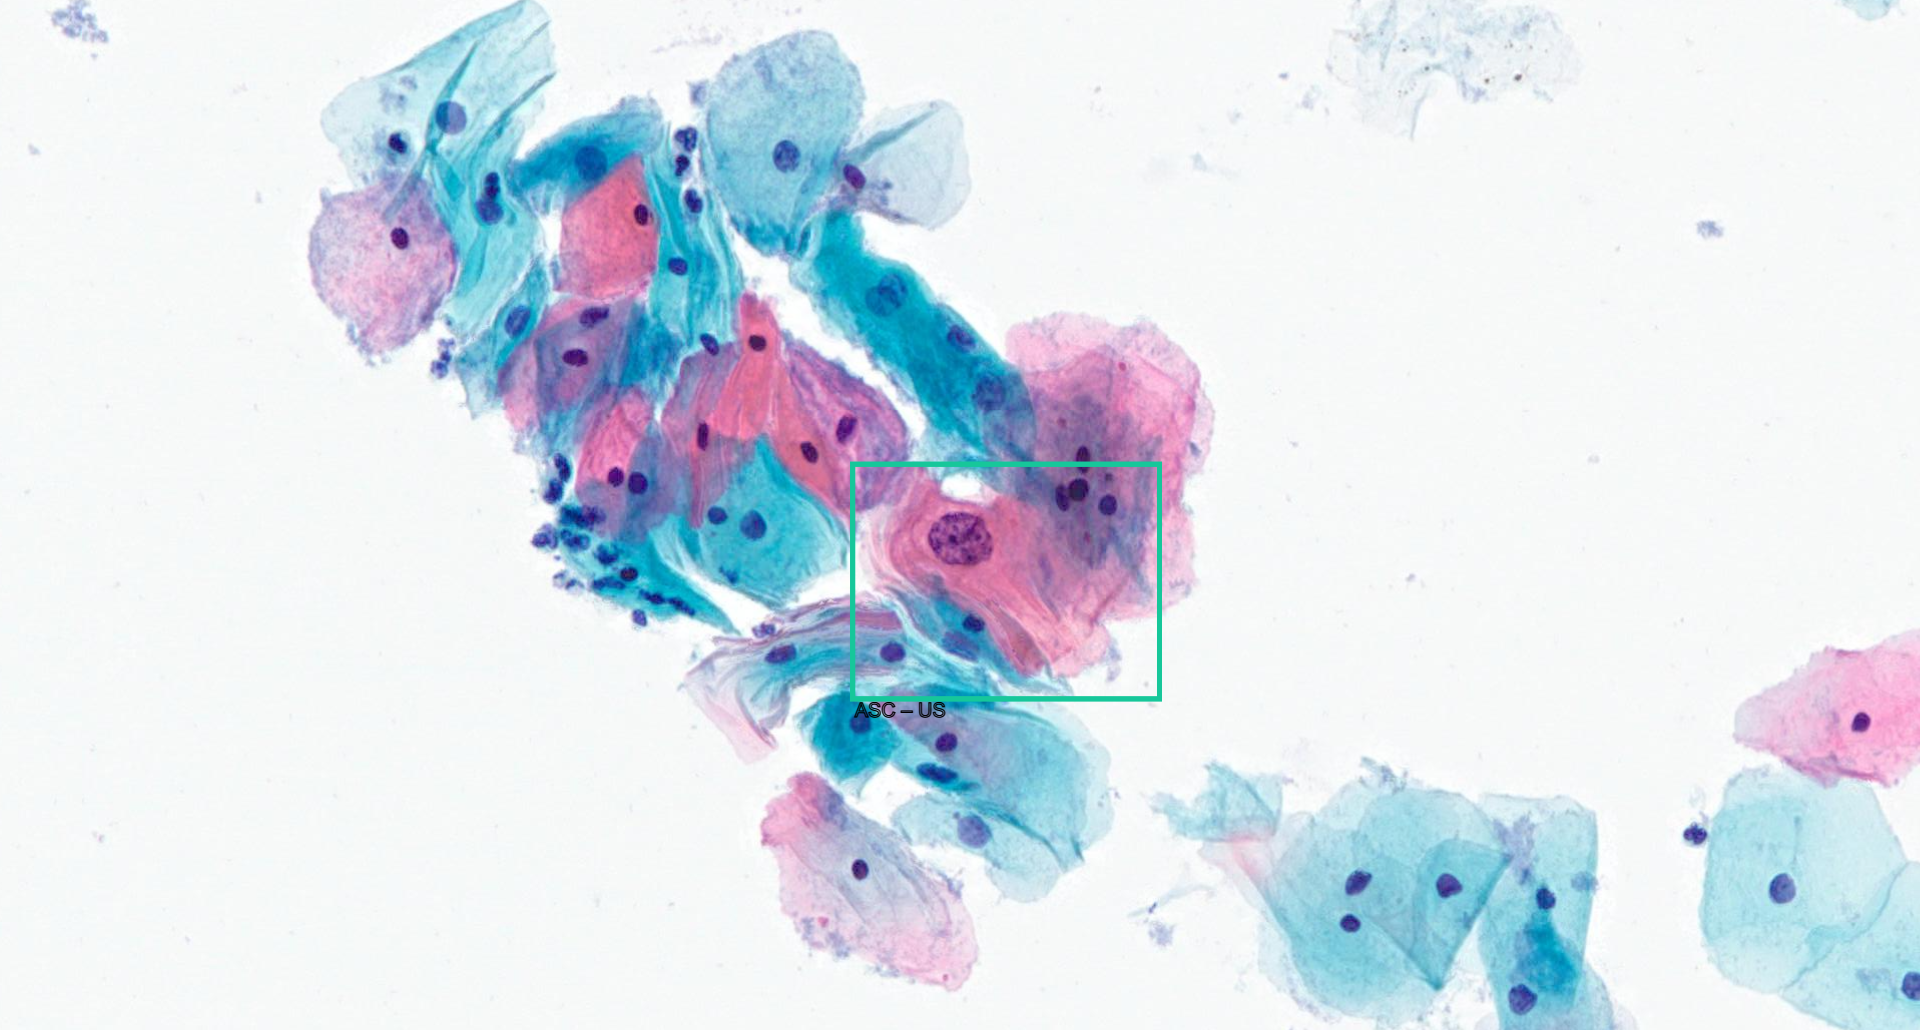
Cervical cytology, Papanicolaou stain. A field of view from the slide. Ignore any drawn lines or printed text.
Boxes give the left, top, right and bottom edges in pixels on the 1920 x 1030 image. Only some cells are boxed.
- left=853, top=464, right=1159, bottom=699: ASC-US
- left=1216, top=742, right=1645, bottom=1030: intermediate squamous cell(s)